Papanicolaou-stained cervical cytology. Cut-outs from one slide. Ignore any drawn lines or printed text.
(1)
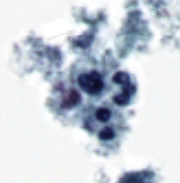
{"finding": "neutrophil(s)"}
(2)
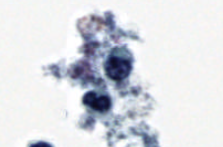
{"finding": "neutrophil(s)"}
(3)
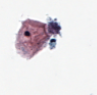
{"finding": "superficial squamous cell(s)", "category": "normal cellular component"}
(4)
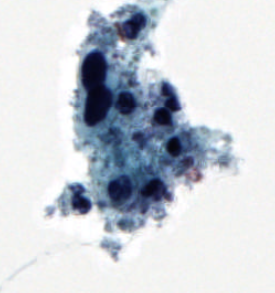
{"finding": "squamous cell carcinoma", "category": "epithelial cell abnormality, squamous"}
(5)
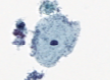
{"finding": "intermediate squamous cell(s)", "category": "normal cellular component"}
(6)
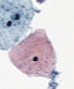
{"finding": "superficial squamous cell(s)", "category": "normal cellular component"}
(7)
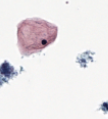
{"finding": "superficial squamous cell(s)", "category": "normal cellular component"}
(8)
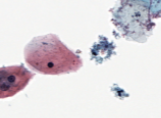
{"finding": "superficial squamous cell(s)", "category": "normal cellular component"}